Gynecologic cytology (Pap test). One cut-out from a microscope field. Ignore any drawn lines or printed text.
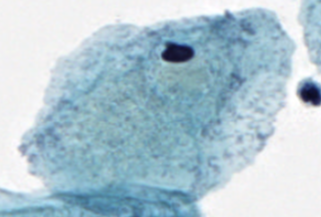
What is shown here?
Superficial squamous cell(s).